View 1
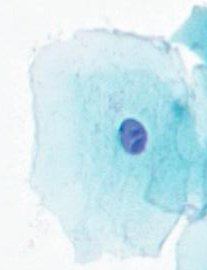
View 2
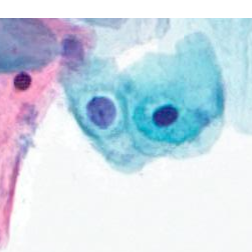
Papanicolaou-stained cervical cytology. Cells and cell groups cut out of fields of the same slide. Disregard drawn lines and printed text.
View 1: intermediate squamous cell(s)
View 2: squamous cell(s) with repair